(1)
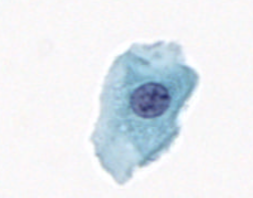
Cervical Pap test under the microscope.
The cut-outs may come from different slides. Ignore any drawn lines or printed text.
Interpretation: squamous cell(s) with repair.
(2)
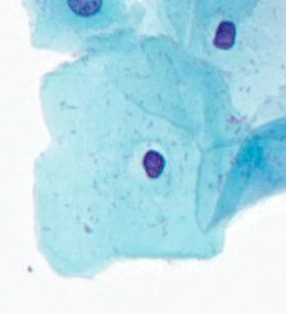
Interpretation: superficial squamous cell(s).